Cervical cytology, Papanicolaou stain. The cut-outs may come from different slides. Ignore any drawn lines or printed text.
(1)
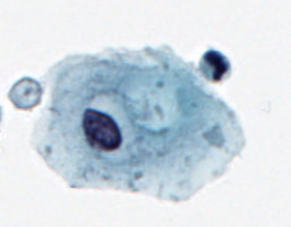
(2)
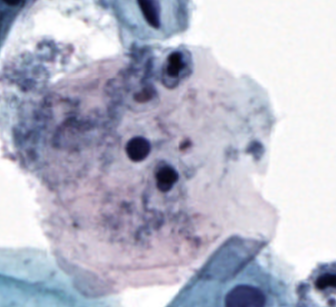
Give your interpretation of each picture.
Image 1: intermediate squamous cell(s)
Image 2: superficial squamous cell(s)